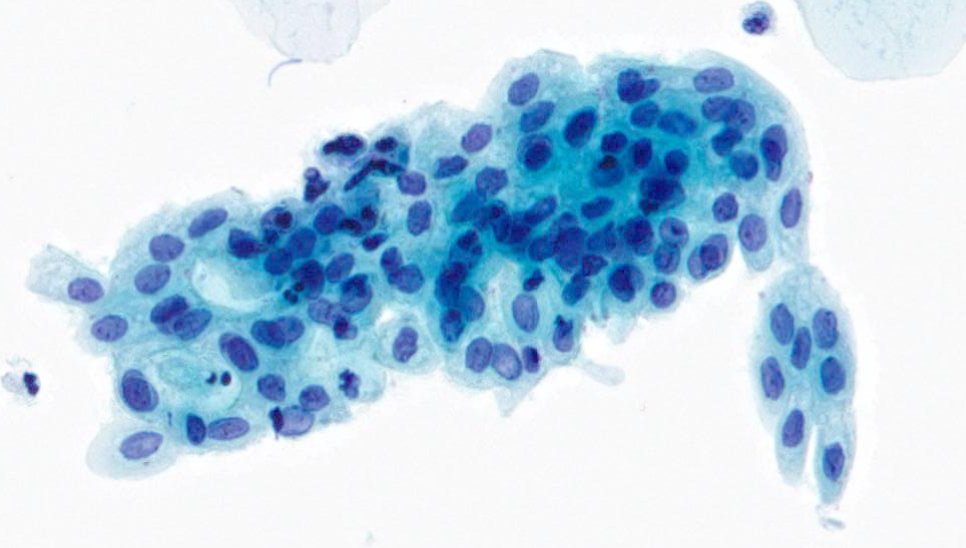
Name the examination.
Pap test, light microscopy.
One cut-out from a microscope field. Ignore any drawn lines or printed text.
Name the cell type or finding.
This shows squamous metaplasia.